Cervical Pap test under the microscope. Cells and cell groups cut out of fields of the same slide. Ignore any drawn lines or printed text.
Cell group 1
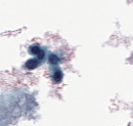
This shows high-grade squamous intraepithelial lesion (HSIL).
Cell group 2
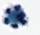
The finding here is polymorphonuclear neutrophil(s).
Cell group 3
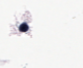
This shows ASC-H.